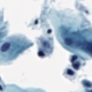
Gynecologic cytology (Pap test).
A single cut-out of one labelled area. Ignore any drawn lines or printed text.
Finding: Trichomonas vaginalis
Category: organism